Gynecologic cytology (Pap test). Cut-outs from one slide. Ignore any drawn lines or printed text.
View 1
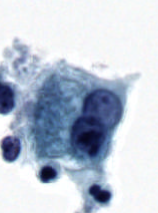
Read as endocervical glandular cell(s).
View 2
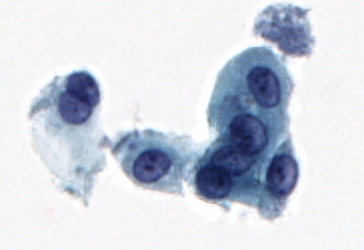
Seen here: atypical squamous cells, cannot exclude HSIL (ASC-H) (category: epithelial cell abnormality, squamous).
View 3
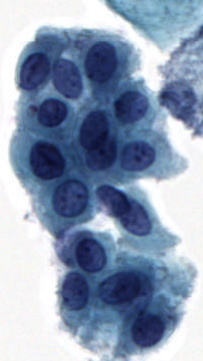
High-grade squamous intraepithelial lesion (HSIL).